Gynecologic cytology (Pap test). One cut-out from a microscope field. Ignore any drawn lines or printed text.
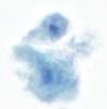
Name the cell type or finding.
This shows Trichomonas vaginalis.